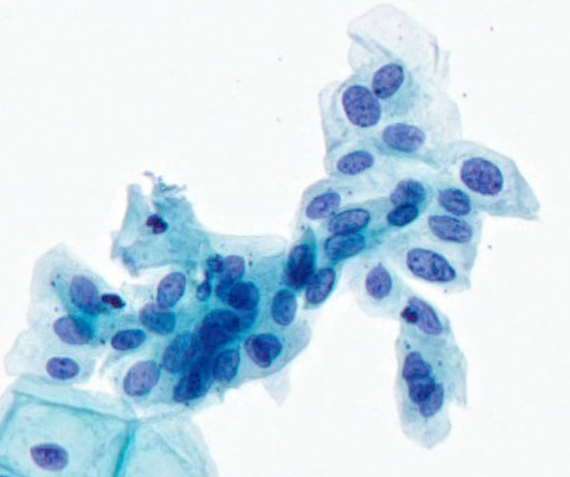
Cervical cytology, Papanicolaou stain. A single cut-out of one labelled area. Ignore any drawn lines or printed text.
The finding here is squamous metaplasia.